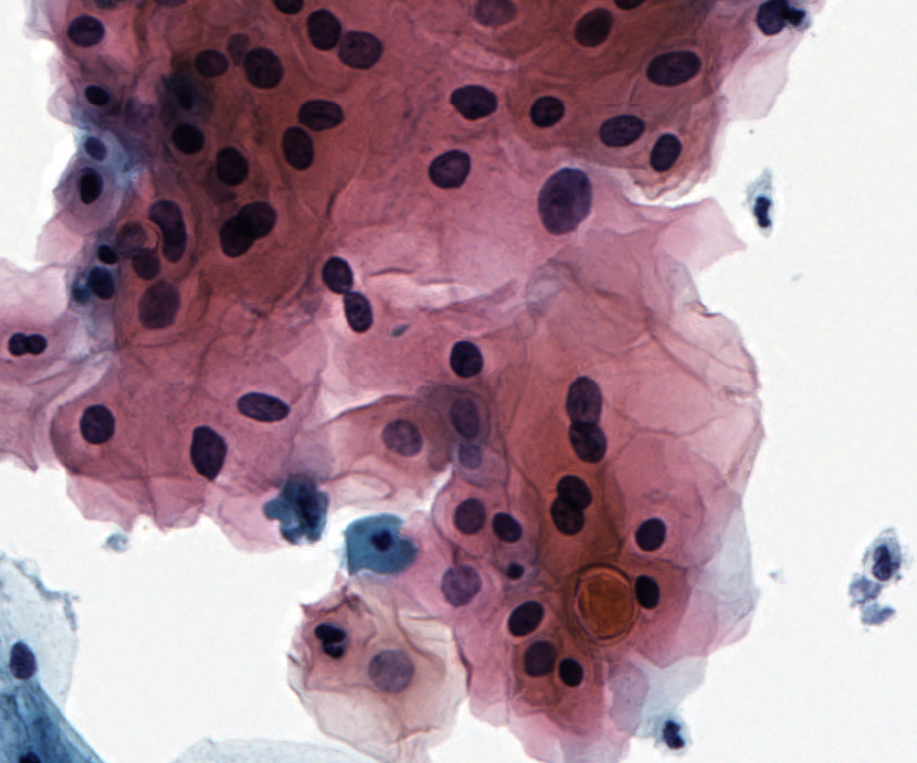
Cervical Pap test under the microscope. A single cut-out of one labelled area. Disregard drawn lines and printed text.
Finding: atypical squamous cells of undetermined significance (ASC-US)
Category: epithelial cell abnormality, squamous